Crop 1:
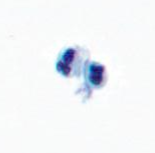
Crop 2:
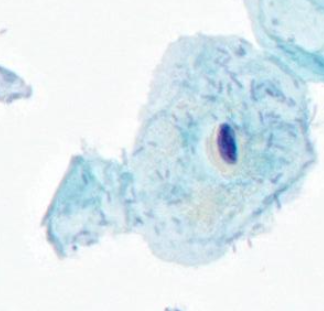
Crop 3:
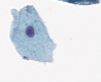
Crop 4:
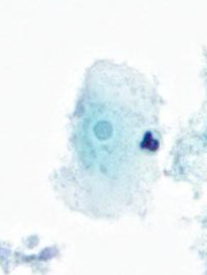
Papanicolaou-stained cervical cytology.
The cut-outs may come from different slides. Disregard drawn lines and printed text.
Crop 1: neutrophil(s)
Crop 2: superficial squamous cell(s)
Crop 3: intermediate squamous cell(s)
Crop 4: Trichomonas vaginalis